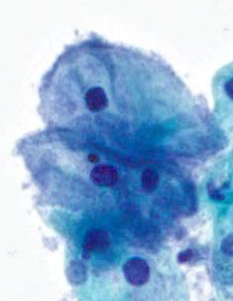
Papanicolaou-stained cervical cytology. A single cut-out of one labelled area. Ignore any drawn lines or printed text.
Seen here: Gardnerella vaginalis (category: organism).